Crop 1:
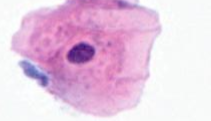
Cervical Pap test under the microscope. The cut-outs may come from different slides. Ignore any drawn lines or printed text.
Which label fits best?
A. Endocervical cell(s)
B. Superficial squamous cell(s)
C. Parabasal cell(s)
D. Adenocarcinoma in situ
B. Superficial squamous cell(s)
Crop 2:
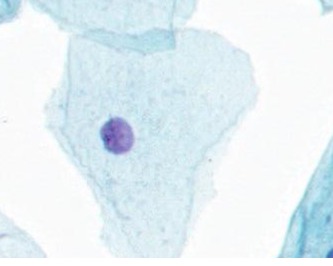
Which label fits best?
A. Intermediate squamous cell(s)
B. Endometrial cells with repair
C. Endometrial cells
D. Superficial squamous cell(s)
A. Intermediate squamous cell(s)